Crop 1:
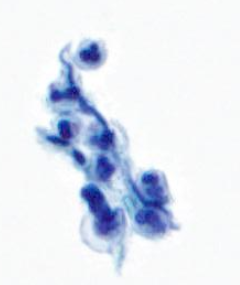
Pap test, light microscopy.
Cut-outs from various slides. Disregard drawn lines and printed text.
{"finding": "neutrophil(s)"}
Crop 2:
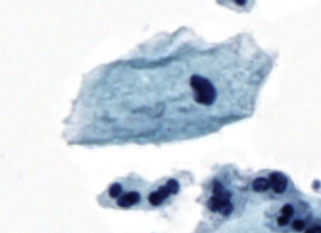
{"finding": "superficial squamous cell(s)", "category": "normal cellular component"}